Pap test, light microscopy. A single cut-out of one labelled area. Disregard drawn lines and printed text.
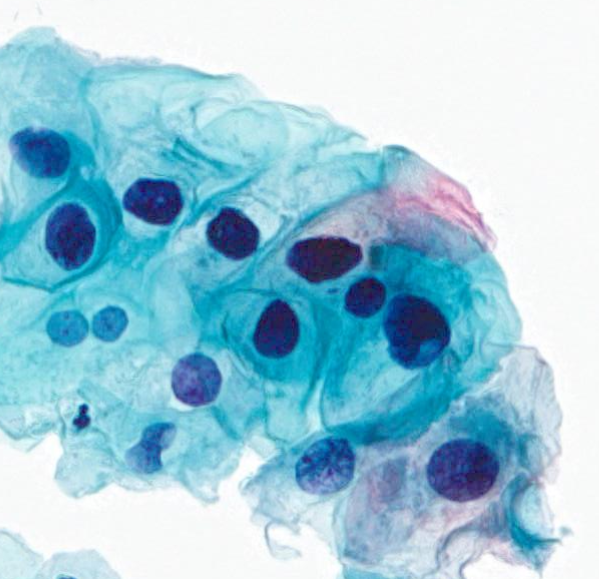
The finding here is low-grade squamous intraepithelial lesion (LSIL).